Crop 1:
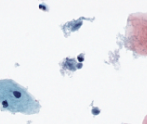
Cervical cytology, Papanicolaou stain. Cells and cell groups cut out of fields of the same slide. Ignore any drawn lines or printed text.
Finding: Trichomonas vaginalis
Category: organism
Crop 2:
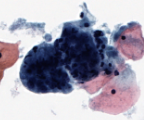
Finding: endocervical glandular cell(s)
Category: normal cellular component
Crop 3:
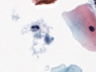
Finding: Trichomonas vaginalis
Category: organism
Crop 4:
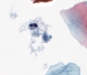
Finding: Trichomonas vaginalis
Category: organism
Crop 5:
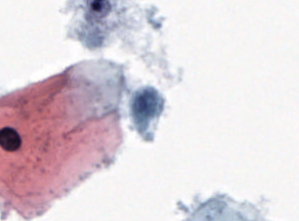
Finding: Trichomonas vaginalis
Category: organism
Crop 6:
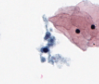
Finding: Trichomonas vaginalis
Category: organism